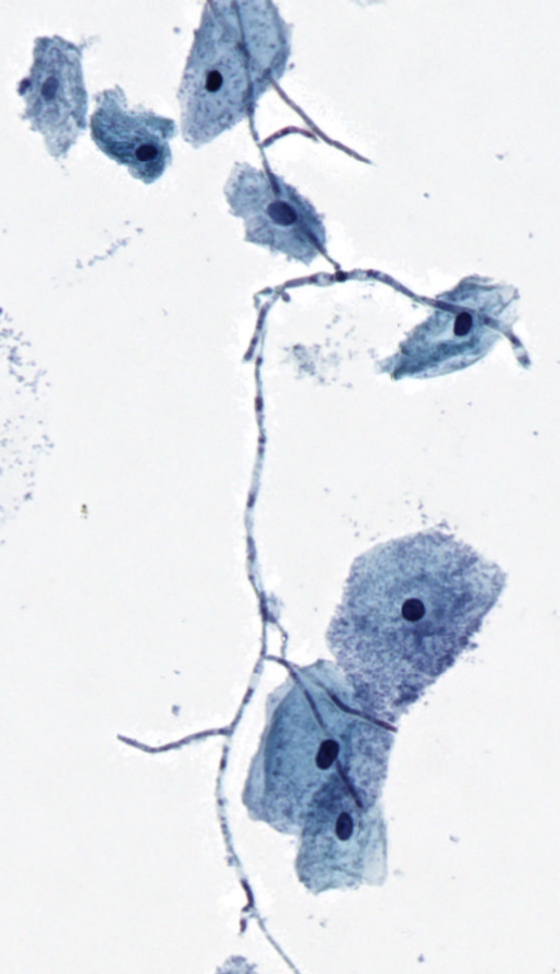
Cervical Pap test under the microscope.
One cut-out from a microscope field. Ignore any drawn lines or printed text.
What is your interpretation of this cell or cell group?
This shows Candida spp.